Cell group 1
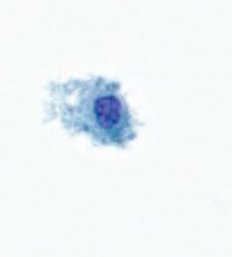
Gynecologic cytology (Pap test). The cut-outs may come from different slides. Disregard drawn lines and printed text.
Parabasal cell(s).
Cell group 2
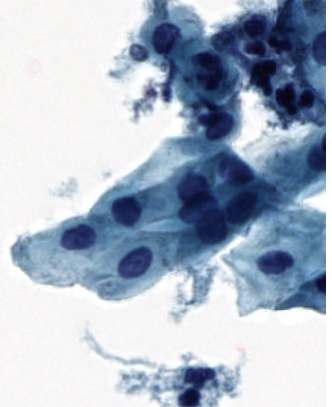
Parabasal cell(s).
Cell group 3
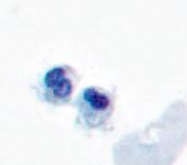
The finding here is polymorphonuclear neutrophil(s).
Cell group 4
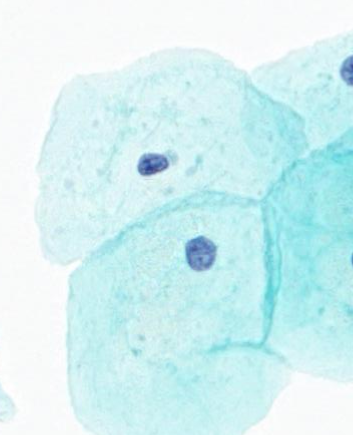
Intermediate squamous cell(s). Category: normal cellular component.
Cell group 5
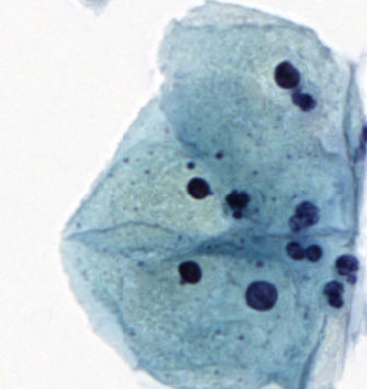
Interpretation: intermediate squamous cell(s).
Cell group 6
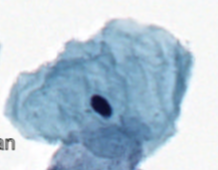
Superficial squamous cell(s).
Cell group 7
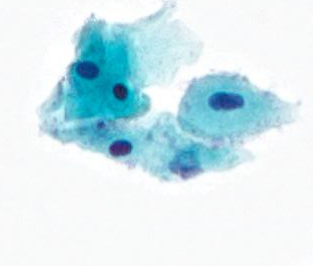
Intermediate squamous cell(s).
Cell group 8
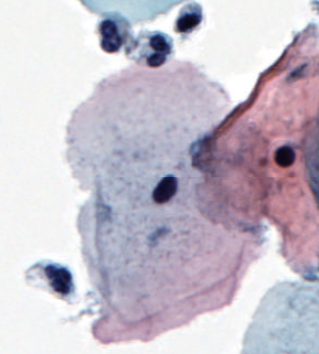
This shows superficial squamous cell(s).